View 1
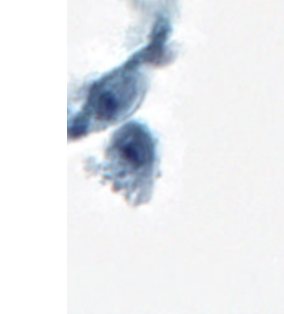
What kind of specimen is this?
Papanicolaou-stained cervical cytology.
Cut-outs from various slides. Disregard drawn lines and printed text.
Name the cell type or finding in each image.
Trichomonas vaginalis.
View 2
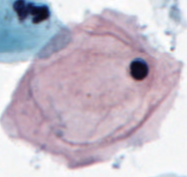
The finding here is superficial squamous cell(s).
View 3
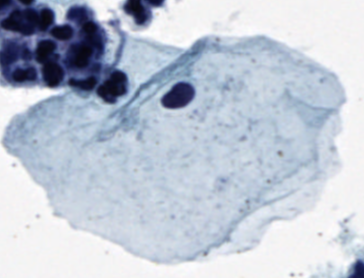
Superficial squamous cell(s). Category: normal cellular component.
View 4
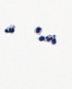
This shows polymorphonuclear neutrophil(s).
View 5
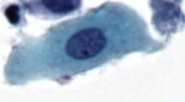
This shows low-grade squamous intraepithelial lesion (LSIL).
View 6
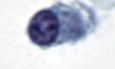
Endocervical cell(s).
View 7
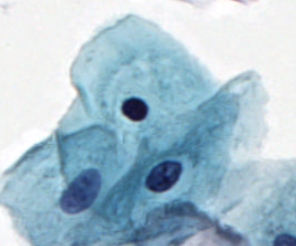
Intermediate squamous cell(s).
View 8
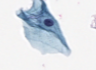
Intermediate squamous cell(s). Category: normal cellular component.